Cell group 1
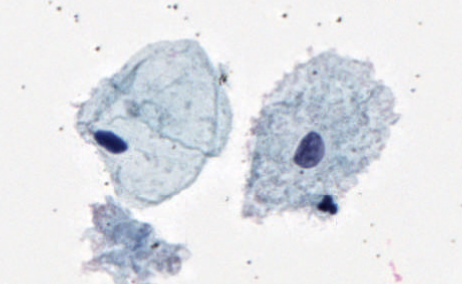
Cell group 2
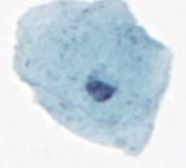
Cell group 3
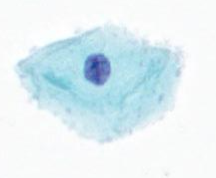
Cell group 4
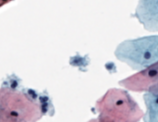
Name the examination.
Cervical Pap test under the microscope.
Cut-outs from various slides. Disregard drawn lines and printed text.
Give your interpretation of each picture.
Cell group 1: intermediate squamous cell(s)
Cell group 2: intermediate squamous cell(s)
Cell group 3: intermediate squamous cell(s)
Cell group 4: Trichomonas vaginalis